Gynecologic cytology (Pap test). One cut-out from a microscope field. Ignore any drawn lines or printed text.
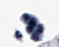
{"finding": "neutrophil(s)"}